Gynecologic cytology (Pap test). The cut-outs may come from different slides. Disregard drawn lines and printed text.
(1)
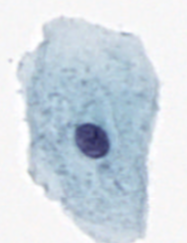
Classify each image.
This shows intermediate squamous cell(s).
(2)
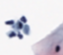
Seen here: Trichomonas vaginalis (category: organism).
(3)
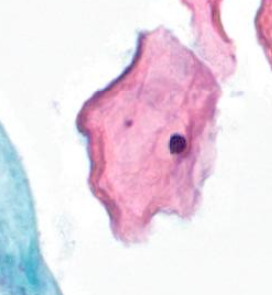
Superficial squamous cell(s).
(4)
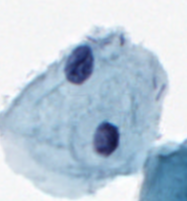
Intermediate squamous cell(s).
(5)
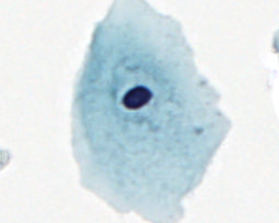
Interpretation: superficial squamous cell(s).